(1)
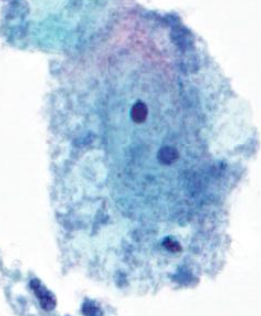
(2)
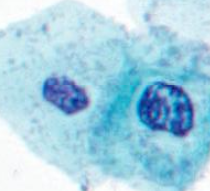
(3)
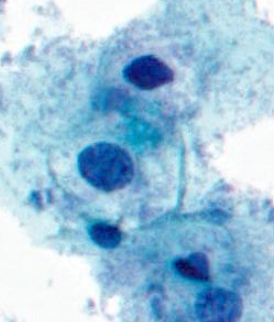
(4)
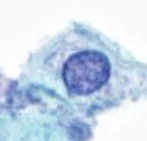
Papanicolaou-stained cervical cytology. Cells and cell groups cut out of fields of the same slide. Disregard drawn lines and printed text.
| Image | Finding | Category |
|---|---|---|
| 1 | Gardnerella vaginalis | organism |
| 2 | LSIL | epithelial cell abnormality, squamous |
| 3 | LSIL | epithelial cell abnormality, squamous |
| 4 | LSIL | epithelial cell abnormality, squamous |